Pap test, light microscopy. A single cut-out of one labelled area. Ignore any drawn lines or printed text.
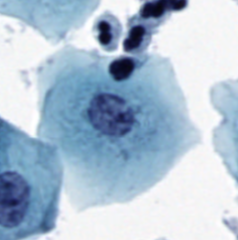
The finding here is intermediate squamous cell(s).